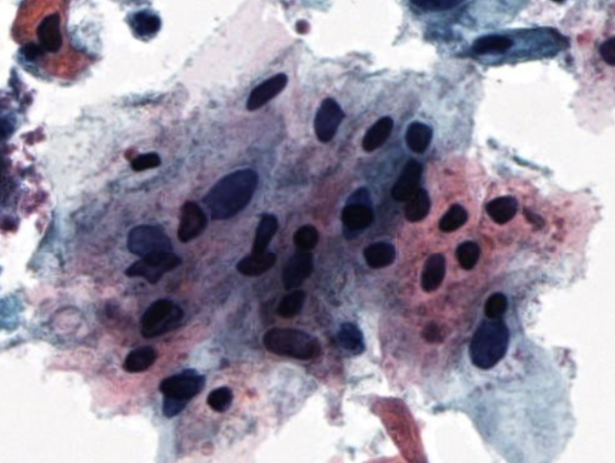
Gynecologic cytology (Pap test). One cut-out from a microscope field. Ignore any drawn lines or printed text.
Seen here: squamous cell carcinoma (SCC) (category: epithelial cell abnormality, squamous).